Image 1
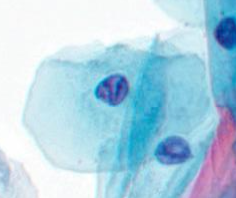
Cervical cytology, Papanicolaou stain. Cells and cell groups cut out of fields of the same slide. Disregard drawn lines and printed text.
{"finding": "intermediate squamous cell(s)", "category": "normal cellular component"}
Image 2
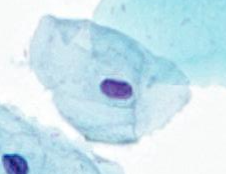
{"finding": "intermediate squamous cell(s)", "category": "normal cellular component"}
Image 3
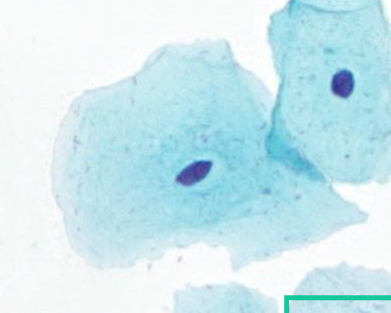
{"finding": "intermediate squamous cell(s)", "category": "normal cellular component"}
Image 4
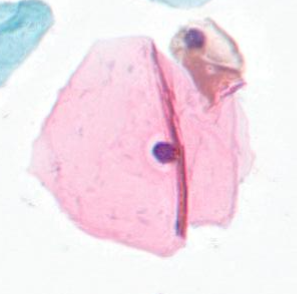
{"finding": "superficial squamous cell(s)", "category": "normal cellular component"}